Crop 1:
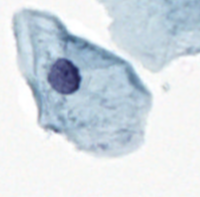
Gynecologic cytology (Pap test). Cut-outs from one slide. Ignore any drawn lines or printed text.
The finding here is intermediate squamous cell(s).
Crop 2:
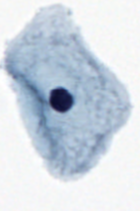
Seen here: superficial squamous cell(s) (category: normal cellular component).
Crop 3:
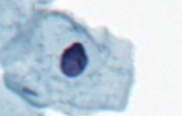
Read as intermediate squamous cell(s).
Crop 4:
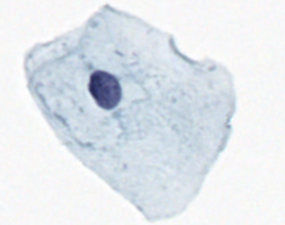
Interpretation: intermediate squamous cell(s).
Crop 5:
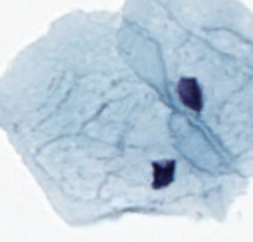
Superficial squamous cell(s). Category: normal cellular component.